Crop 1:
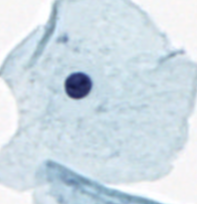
Pap test, light microscopy.
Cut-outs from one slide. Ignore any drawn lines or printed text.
Finding: superficial squamous cell(s)
Category: normal cellular component
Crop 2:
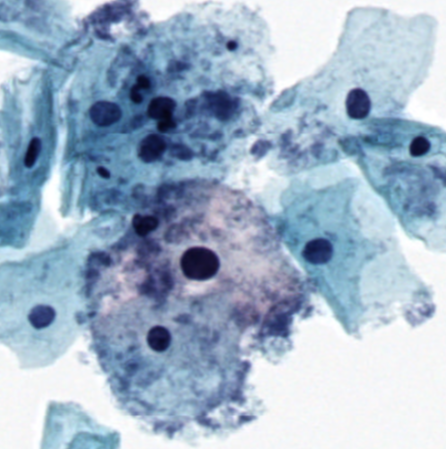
Finding: shift in flora suggestive of bacterial vaginosis
Category: organism
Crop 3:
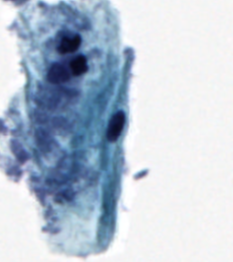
Finding: superficial squamous cell(s)
Category: normal cellular component
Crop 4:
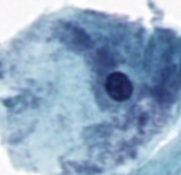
Finding: shift in flora suggestive of bacterial vaginosis
Category: organism